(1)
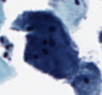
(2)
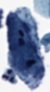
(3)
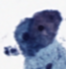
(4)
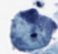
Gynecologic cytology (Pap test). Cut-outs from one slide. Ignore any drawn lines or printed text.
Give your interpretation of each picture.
Image 1: Gardnerella vaginalis
Image 2: Gardnerella vaginalis
Image 3: Gardnerella vaginalis
Image 4: Gardnerella vaginalis